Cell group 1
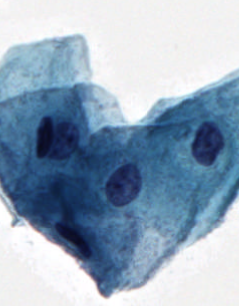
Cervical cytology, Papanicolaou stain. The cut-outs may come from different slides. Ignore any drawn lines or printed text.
The finding here is intermediate squamous cell(s).
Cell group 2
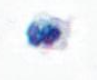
Read as neutrophil(s).
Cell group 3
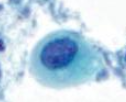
Seen here: atypical squamous cells, cannot exclude HSIL (ASC-H) (category: epithelial cell abnormality, squamous).